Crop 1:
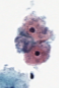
Cervical Pap test under the microscope.
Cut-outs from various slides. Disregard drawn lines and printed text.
Read as shift in flora suggestive of bacterial vaginosis.
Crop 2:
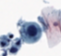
The finding here is squamous metaplasia.
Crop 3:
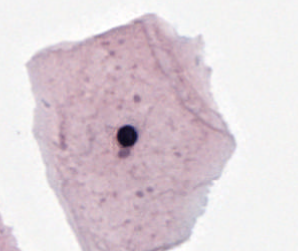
Superficial squamous cell(s). Category: normal cellular component.
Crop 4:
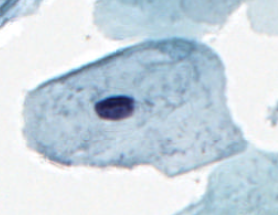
Intermediate squamous cell(s).
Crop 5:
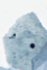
Seen here: superficial squamous cell(s) (category: normal cellular component).
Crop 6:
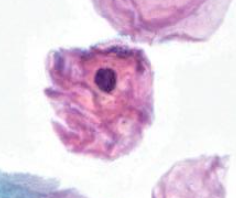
This shows superficial squamous cell(s).
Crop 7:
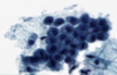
Endocervical cell(s). Category: normal cellular component.
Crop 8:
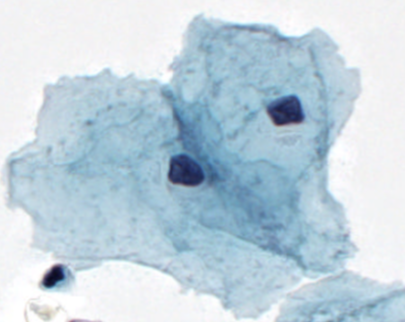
Intermediate squamous cell(s).